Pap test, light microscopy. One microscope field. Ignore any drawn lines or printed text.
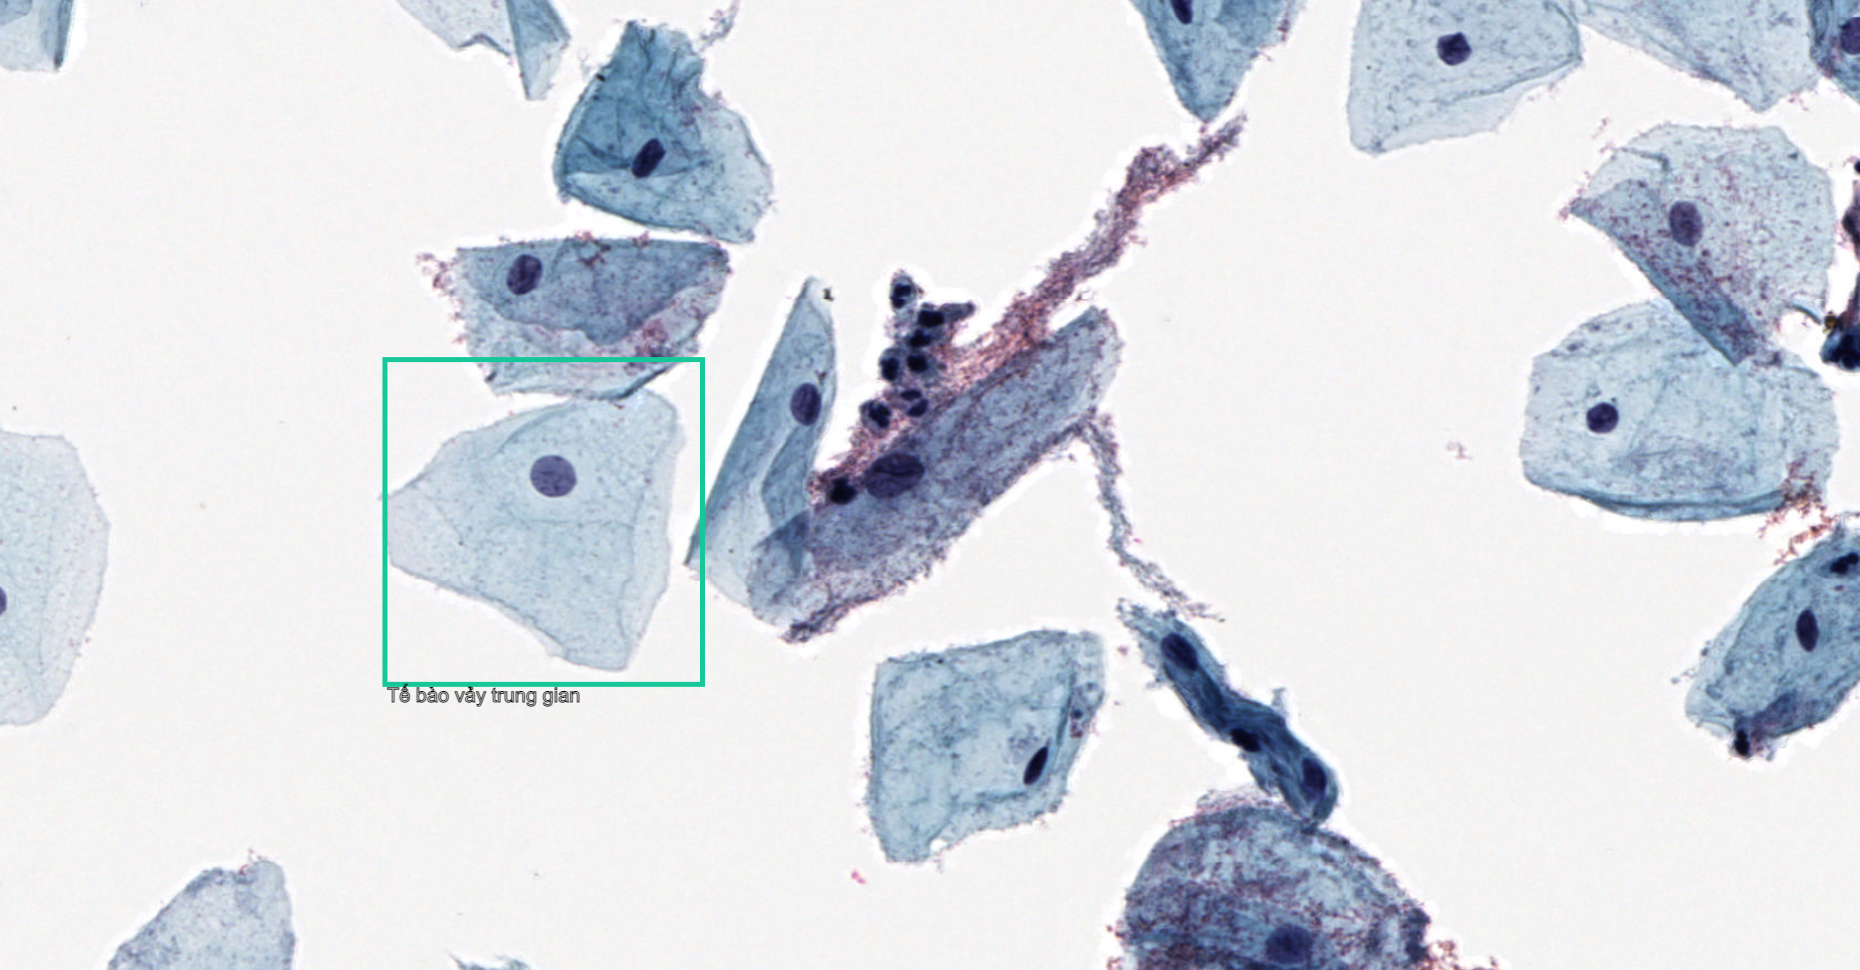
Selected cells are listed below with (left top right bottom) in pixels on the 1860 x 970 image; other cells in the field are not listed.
Intermediate squamous cell(s) at (385 360 702 684)
Intermediate squamous cell(s) at (519 33 805 251)
Superficial squamous cell(s) at (828 614 1128 860)
Intermediate squamous cell(s) at (1467 233 1859 541)